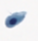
Gynecologic cytology (Pap test).
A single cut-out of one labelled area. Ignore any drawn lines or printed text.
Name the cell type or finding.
Read as squamous metaplasia.